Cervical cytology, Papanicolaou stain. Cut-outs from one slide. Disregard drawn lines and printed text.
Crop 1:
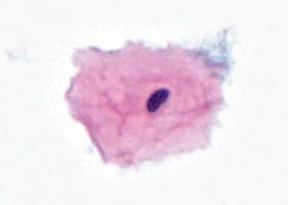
The finding here is superficial squamous cell(s).
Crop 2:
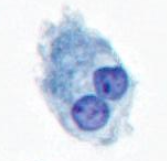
The finding here is endocervical glandular cell(s).
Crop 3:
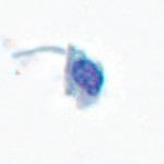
Read as histiocyte(s).
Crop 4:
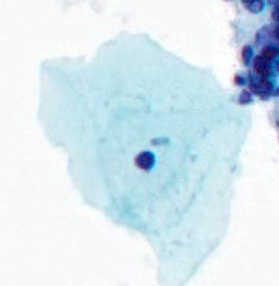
Superficial squamous cell(s).